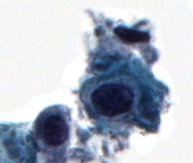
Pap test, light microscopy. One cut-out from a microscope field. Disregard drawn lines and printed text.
HSIL.